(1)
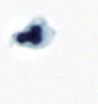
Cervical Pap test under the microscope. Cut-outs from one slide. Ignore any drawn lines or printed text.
Finding: polymorphonuclear neutrophil(s)
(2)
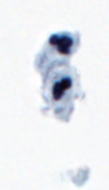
Finding: polymorphonuclear neutrophil(s)
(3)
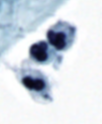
Finding: polymorphonuclear neutrophil(s)